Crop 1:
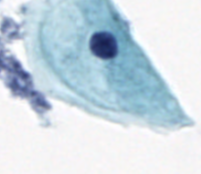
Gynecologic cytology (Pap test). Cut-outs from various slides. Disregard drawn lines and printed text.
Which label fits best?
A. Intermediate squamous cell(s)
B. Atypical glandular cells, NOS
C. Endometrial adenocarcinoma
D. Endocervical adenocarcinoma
A. Intermediate squamous cell(s)
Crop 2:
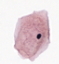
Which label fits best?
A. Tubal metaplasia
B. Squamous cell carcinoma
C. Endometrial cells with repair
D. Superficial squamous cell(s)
D. Superficial squamous cell(s)